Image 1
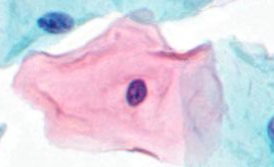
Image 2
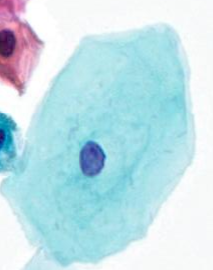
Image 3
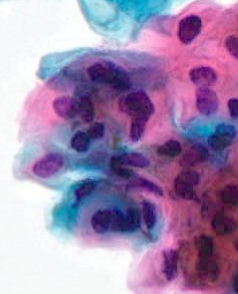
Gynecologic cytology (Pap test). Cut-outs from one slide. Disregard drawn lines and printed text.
{"image_1": "superficial squamous cell(s)", "image_2": "intermediate squamous cell(s)", "image_3": "ASC-US"}